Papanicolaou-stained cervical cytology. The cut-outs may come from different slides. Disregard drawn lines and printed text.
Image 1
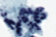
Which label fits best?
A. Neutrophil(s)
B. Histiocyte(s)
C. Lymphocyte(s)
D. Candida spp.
A. Neutrophil(s)
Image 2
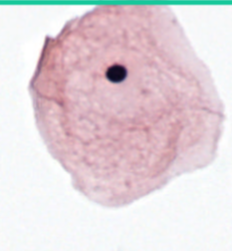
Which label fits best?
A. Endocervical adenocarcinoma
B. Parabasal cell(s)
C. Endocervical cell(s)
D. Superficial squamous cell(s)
D. Superficial squamous cell(s)